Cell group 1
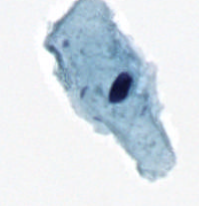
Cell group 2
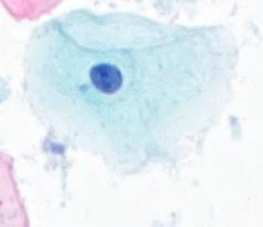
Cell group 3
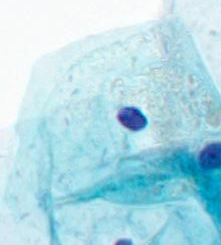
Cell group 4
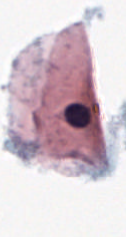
Gynecologic cytology (Pap test).
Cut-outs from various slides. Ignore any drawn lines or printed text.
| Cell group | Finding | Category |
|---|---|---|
| 1 | superficial squamous cell(s) | normal cellular component |
| 2 | intermediate squamous cell(s) | normal cellular component |
| 3 | superficial squamous cell(s) | normal cellular component |
| 4 | superficial squamous cell(s) | normal cellular component |